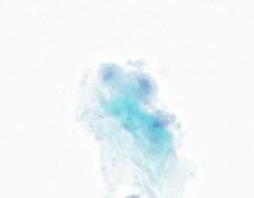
Pap test, light microscopy.
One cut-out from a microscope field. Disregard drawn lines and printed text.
Trichomonas vaginalis.